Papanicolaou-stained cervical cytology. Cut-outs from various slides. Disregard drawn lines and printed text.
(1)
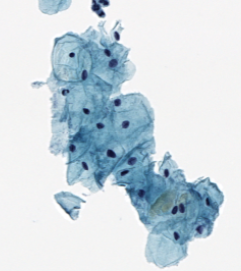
{"finding": "intermediate squamous cell(s)", "category": "normal cellular component"}
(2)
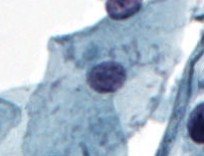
{"finding": "intermediate squamous cell(s)", "category": "normal cellular component"}
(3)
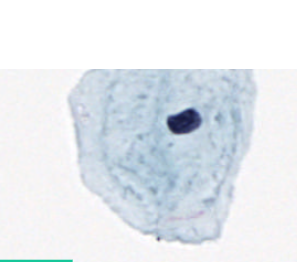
{"finding": "intermediate squamous cell(s)", "category": "normal cellular component"}